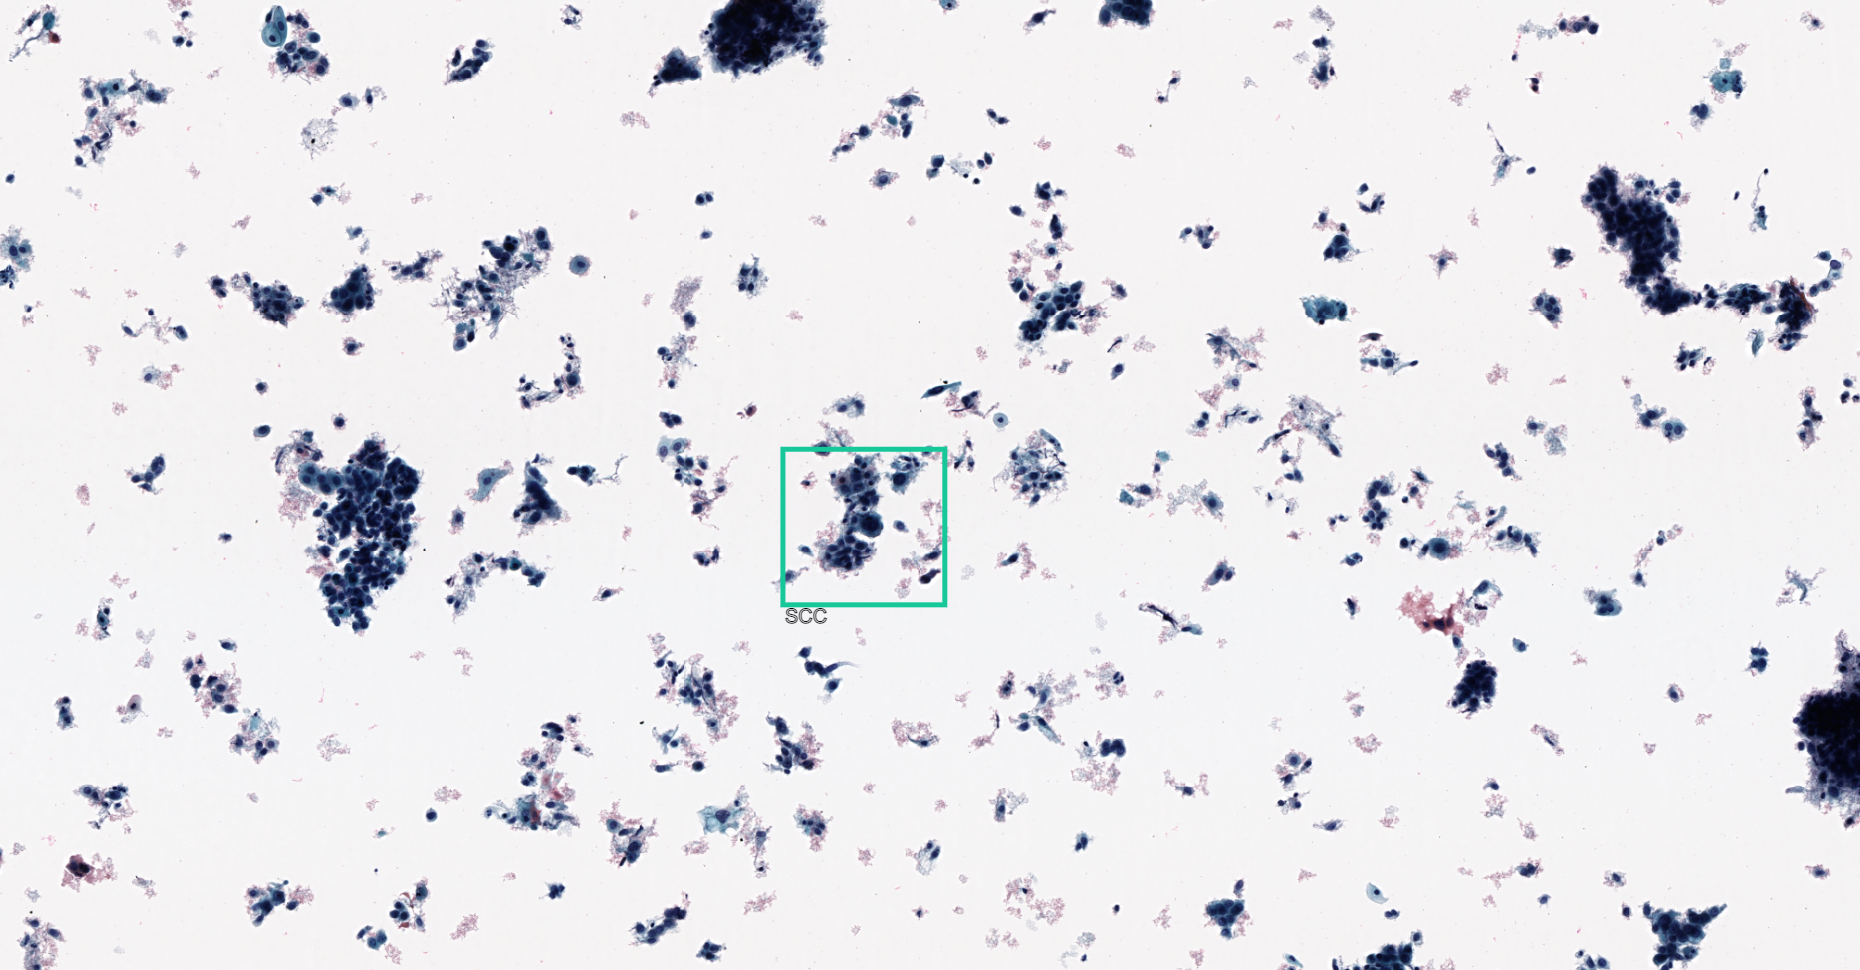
Papanicolaou-stained cervical cytology.
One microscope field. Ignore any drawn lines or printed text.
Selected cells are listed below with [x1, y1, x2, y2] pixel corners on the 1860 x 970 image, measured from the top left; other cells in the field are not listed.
1. Squamous cell carcinoma: [244, 421, 464, 666]
2. Squamous cell carcinoma: [406, 203, 588, 377]
3. Squamous cell carcinoma: [783, 449, 945, 605]
4. Squamous cell carcinoma: [961, 234, 1130, 369]
5. Squamous cell carcinoma: [1418, 619, 1544, 743]
6. Squamous cell carcinoma: [1556, 138, 1767, 346]